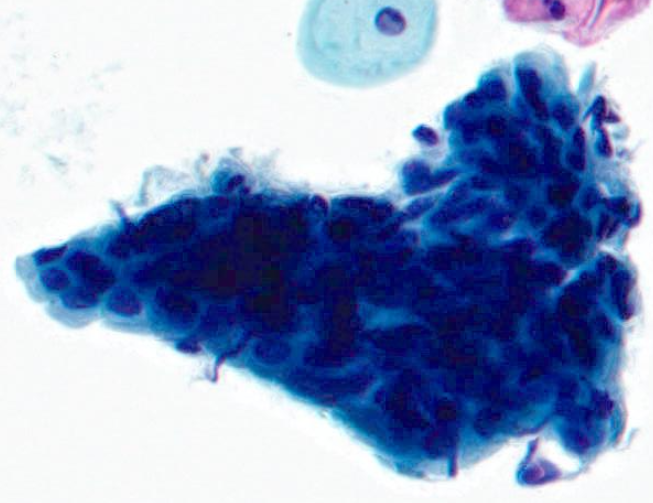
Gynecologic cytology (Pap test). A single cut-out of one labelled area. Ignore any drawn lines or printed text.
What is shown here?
Endocervical cell(s). Category: normal cellular component.